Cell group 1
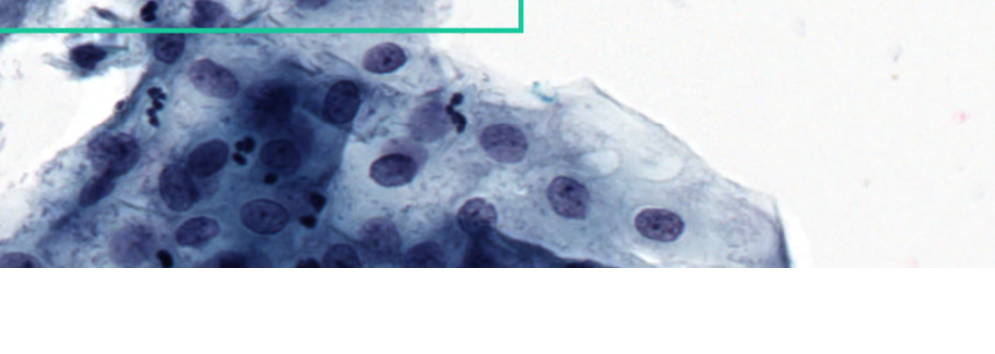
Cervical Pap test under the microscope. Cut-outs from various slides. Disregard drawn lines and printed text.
{"finding": "parabasal cell(s)", "category": "normal cellular component"}
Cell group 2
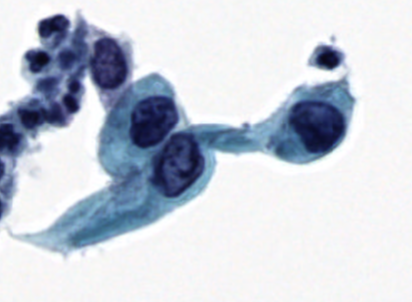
{"finding": "ASC-H", "category": "epithelial cell abnormality, squamous"}